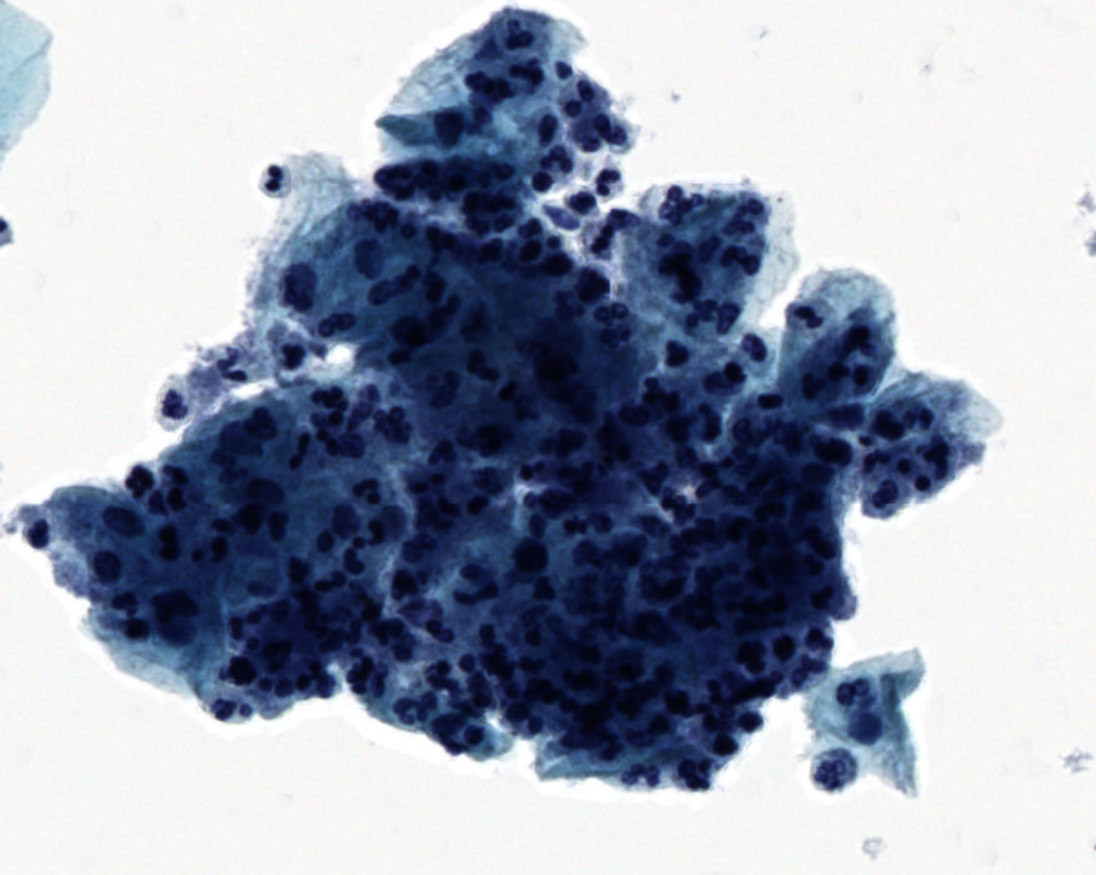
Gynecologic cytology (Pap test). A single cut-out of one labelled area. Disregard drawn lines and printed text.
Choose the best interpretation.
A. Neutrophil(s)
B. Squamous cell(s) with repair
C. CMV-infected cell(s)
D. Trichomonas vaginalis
A. Neutrophil(s)